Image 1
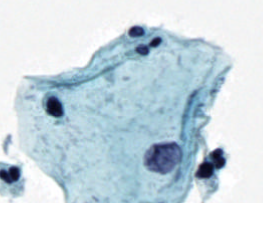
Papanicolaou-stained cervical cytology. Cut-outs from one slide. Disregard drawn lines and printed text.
Intermediate squamous cell(s). Category: normal cellular component.
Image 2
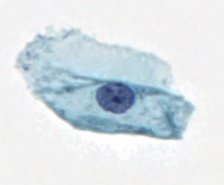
Interpretation: intermediate squamous cell(s).